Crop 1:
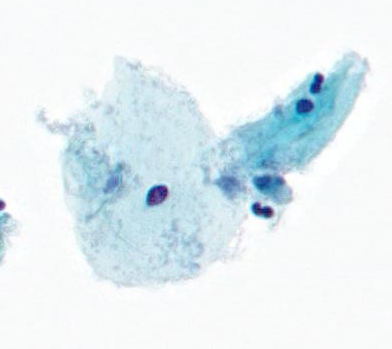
Cervical cytology, Papanicolaou stain.
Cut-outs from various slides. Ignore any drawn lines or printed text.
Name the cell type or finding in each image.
Superficial squamous cell(s). Category: normal cellular component.
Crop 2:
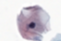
This shows superficial squamous cell(s).
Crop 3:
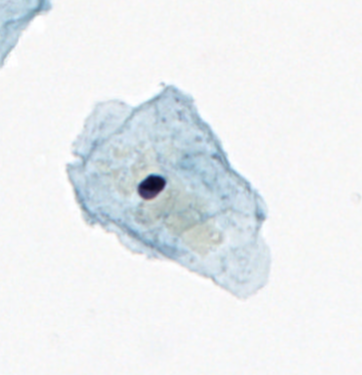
Interpretation: superficial squamous cell(s).
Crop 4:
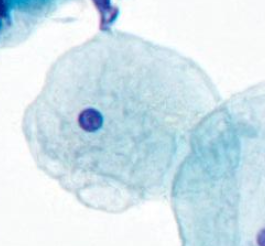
This shows superficial squamous cell(s).